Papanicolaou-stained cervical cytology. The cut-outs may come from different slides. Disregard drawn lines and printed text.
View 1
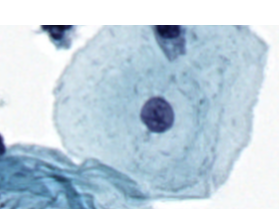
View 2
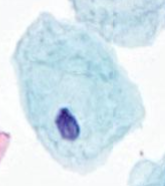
View 1: intermediate squamous cell(s)
View 2: intermediate squamous cell(s)